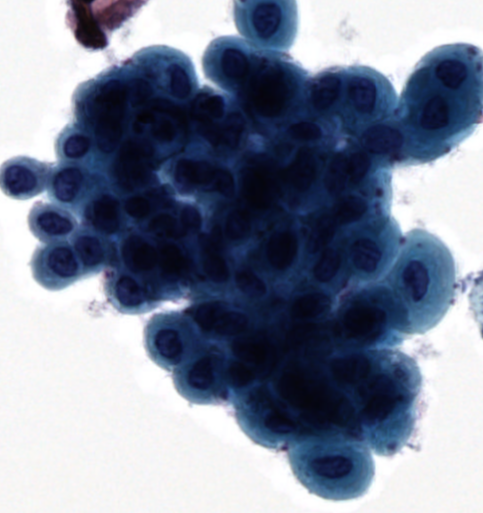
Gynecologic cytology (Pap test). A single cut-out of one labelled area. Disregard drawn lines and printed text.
This shows parabasal cell(s).